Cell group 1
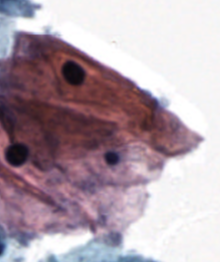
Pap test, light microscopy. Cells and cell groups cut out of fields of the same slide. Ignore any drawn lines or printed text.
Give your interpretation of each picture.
Superficial squamous cell(s). Category: normal cellular component.
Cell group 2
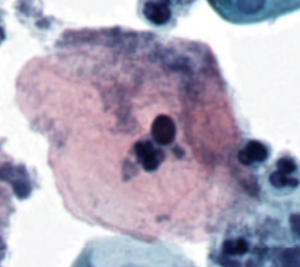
Seen here: superficial squamous cell(s) (category: normal cellular component).